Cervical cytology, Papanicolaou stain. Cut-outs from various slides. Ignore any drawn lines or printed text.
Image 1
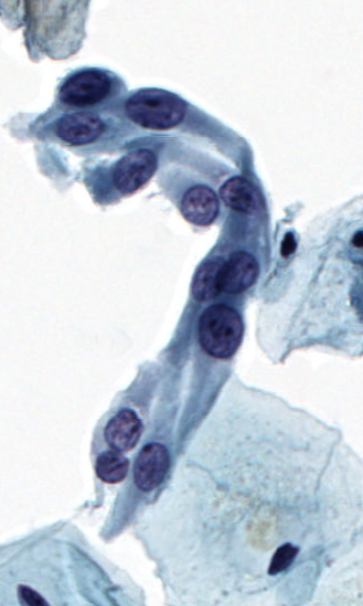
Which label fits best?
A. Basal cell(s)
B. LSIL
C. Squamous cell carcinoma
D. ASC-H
D. ASC-H
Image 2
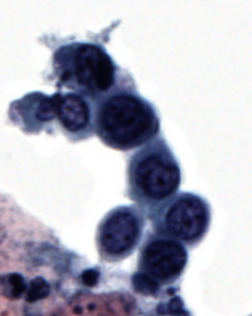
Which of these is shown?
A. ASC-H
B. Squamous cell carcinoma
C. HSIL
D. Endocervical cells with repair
C. HSIL
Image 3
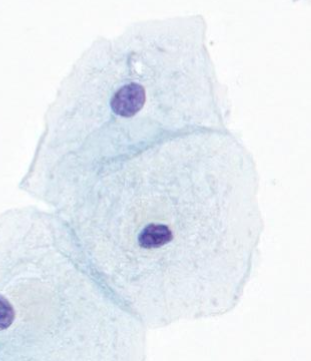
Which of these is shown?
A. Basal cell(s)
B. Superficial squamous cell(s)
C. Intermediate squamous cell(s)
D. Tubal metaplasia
C. Intermediate squamous cell(s)